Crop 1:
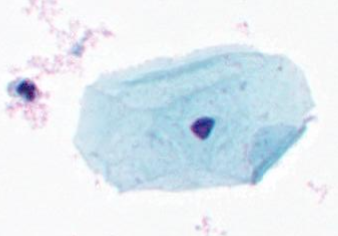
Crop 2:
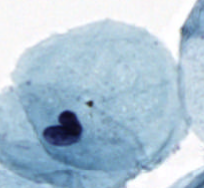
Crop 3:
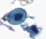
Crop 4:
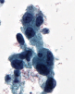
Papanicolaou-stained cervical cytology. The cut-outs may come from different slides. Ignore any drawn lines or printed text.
{"crop_1": "superficial squamous cell(s)", "crop_2": "intermediate squamous cell(s)", "crop_3": "parabasal cell(s)", "crop_4": "ASC-H"}